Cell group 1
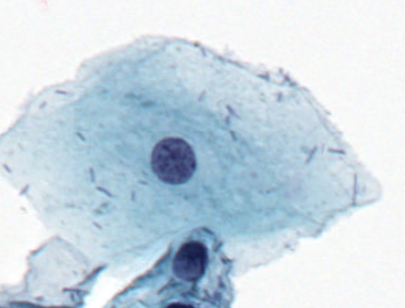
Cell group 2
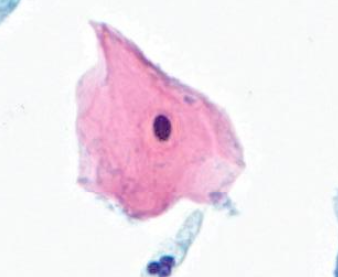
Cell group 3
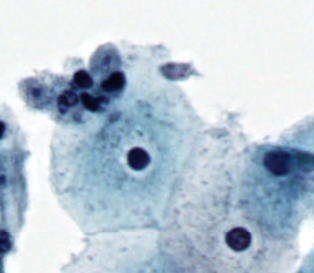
Pap test, light microscopy.
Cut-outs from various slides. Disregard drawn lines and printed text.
Cell group 1: intermediate squamous cell(s)
Cell group 2: superficial squamous cell(s)
Cell group 3: superficial squamous cell(s)